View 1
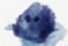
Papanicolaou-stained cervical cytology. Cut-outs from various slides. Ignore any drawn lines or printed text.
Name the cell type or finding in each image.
The finding here is shift in flora suggestive of bacterial vaginosis.
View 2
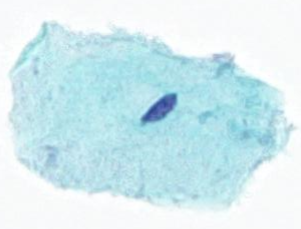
Read as superficial squamous cell(s).
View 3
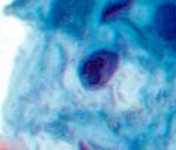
Seen here: intermediate squamous cell(s) (category: normal cellular component).
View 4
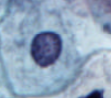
This shows intermediate squamous cell(s).
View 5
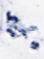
Read as polymorphonuclear neutrophil(s).
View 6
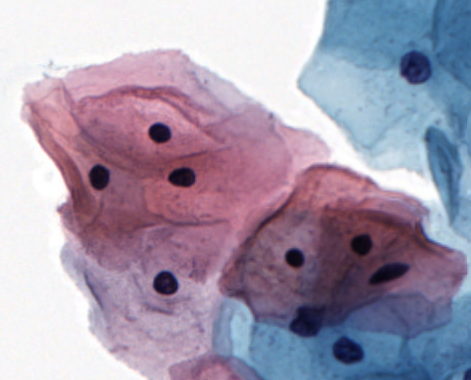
The finding here is superficial squamous cell(s).